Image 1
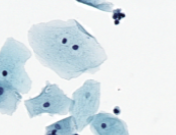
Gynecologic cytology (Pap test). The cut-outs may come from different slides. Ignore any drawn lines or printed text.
Superficial squamous cell(s). Category: normal cellular component.
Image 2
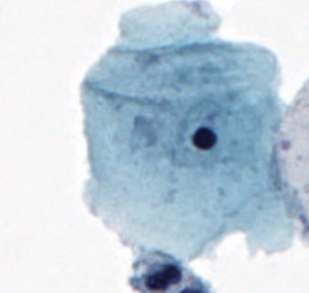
The finding here is superficial squamous cell(s).
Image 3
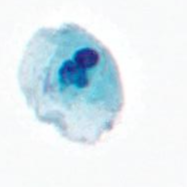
Intermediate squamous cell(s). Category: normal cellular component.
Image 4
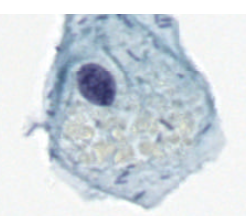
Intermediate squamous cell(s).
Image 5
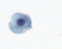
Squamous metaplasia.